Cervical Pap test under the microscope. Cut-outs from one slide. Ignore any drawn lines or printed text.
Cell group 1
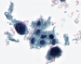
{"finding": "HSIL", "category": "epithelial cell abnormality, squamous"}
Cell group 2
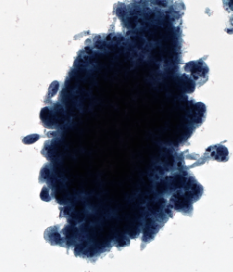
{"finding": "HSIL", "category": "epithelial cell abnormality, squamous"}
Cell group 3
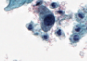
{"finding": "LSIL", "category": "epithelial cell abnormality, squamous"}
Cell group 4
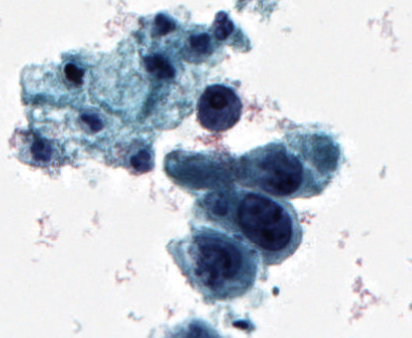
{"finding": "HSIL", "category": "epithelial cell abnormality, squamous"}
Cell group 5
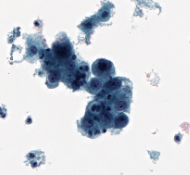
{"finding": "HSIL", "category": "epithelial cell abnormality, squamous"}